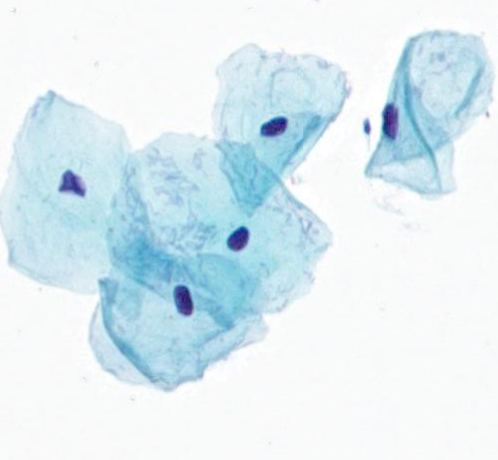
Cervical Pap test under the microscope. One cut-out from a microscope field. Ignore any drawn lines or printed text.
Finding: superficial squamous cell(s)
Category: normal cellular component